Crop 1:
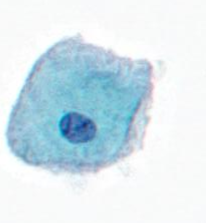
Cervical Pap test under the microscope.
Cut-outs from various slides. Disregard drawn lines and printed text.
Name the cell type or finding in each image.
Squamous metaplasia. Category: non-neoplastic finding.
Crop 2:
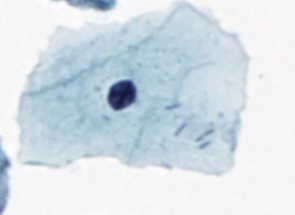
Read as superficial squamous cell(s).
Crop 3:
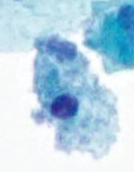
Shift in flora suggestive of bacterial vaginosis. Category: organism.
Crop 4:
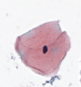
Interpretation: superficial squamous cell(s).
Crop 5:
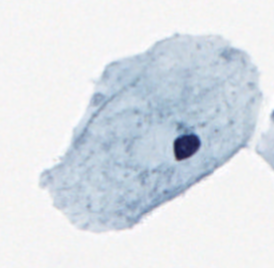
Seen here: superficial squamous cell(s) (category: normal cellular component).
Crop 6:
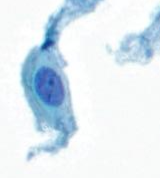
Interpretation: squamous metaplasia.
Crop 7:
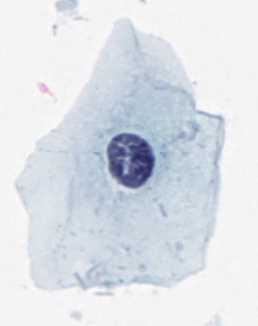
The finding here is intermediate squamous cell(s).
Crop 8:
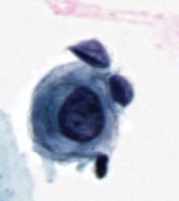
Atypical squamous cells, cannot exclude HSIL (ASC-H). Category: epithelial cell abnormality, squamous.